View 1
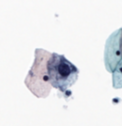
Papanicolaou-stained cervical cytology.
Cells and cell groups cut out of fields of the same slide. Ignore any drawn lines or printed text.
Finding: low-grade squamous intraepithelial lesion (LSIL)
Category: epithelial cell abnormality, squamous
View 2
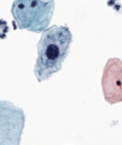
Finding: low-grade squamous intraepithelial lesion (LSIL)
Category: epithelial cell abnormality, squamous